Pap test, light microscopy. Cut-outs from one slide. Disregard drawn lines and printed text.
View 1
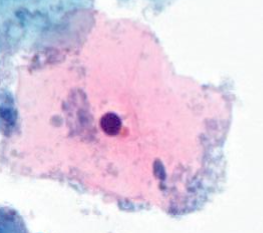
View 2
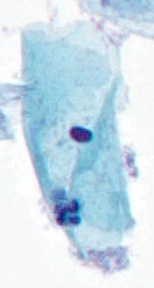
View 1: superficial squamous cell(s)
View 2: superficial squamous cell(s)